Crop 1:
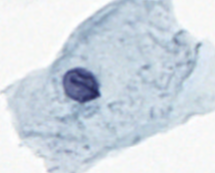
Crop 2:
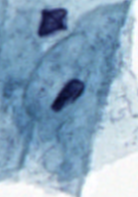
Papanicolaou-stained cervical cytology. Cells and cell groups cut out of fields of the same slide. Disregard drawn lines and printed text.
Crop 1: intermediate squamous cell(s)
Crop 2: superficial squamous cell(s)